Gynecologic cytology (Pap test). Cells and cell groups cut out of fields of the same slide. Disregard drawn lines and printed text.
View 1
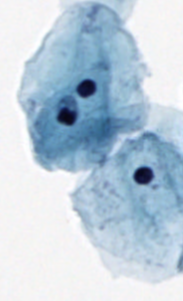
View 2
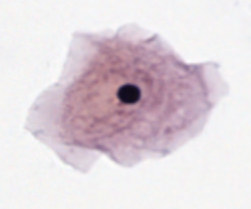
View 1: superficial squamous cell(s)
View 2: superficial squamous cell(s)